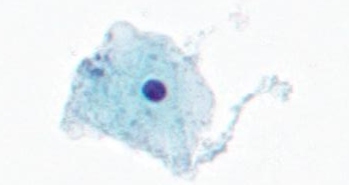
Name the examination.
Pap test, light microscopy.
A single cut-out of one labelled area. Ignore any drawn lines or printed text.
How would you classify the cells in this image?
Interpretation: intermediate squamous cell(s).